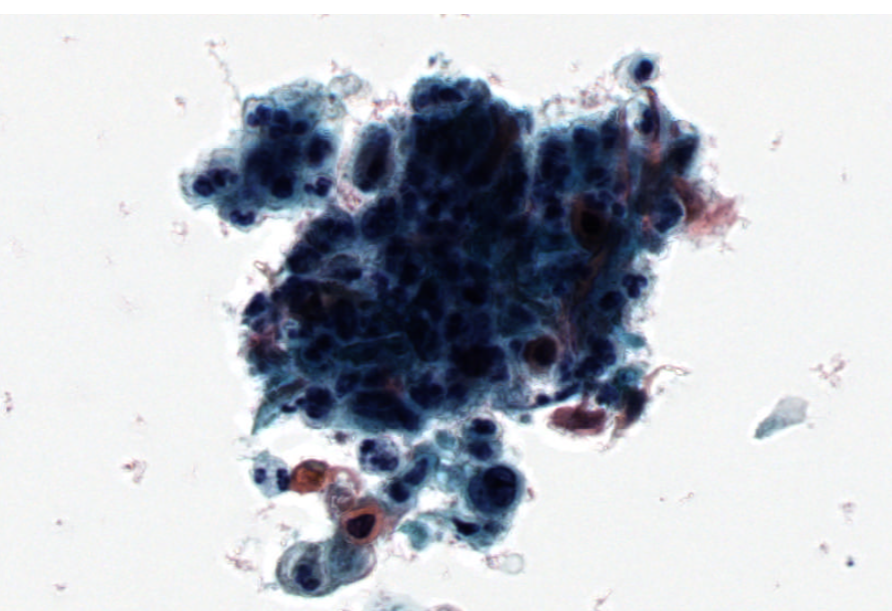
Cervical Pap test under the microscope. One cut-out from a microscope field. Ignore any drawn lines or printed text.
{"finding": "squamous cell carcinoma", "category": "epithelial cell abnormality, squamous"}